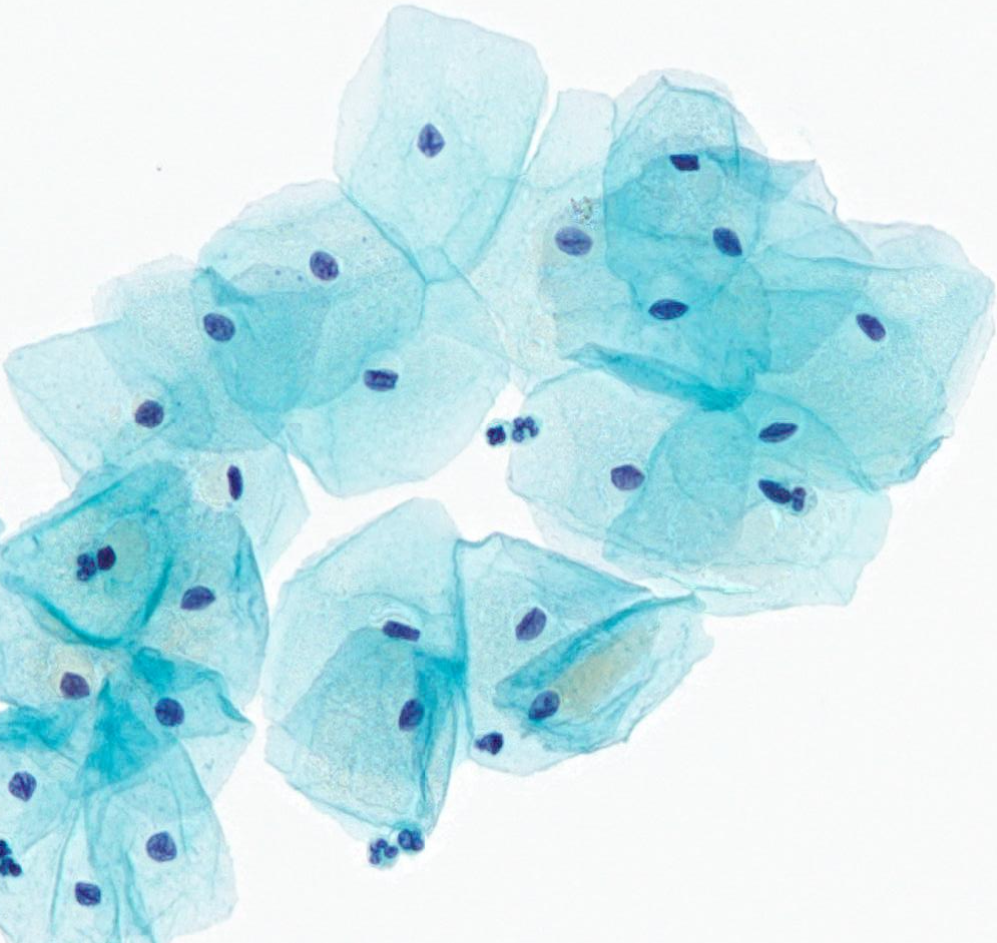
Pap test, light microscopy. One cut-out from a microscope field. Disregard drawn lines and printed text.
Finding: intermediate squamous cell(s)
Category: normal cellular component